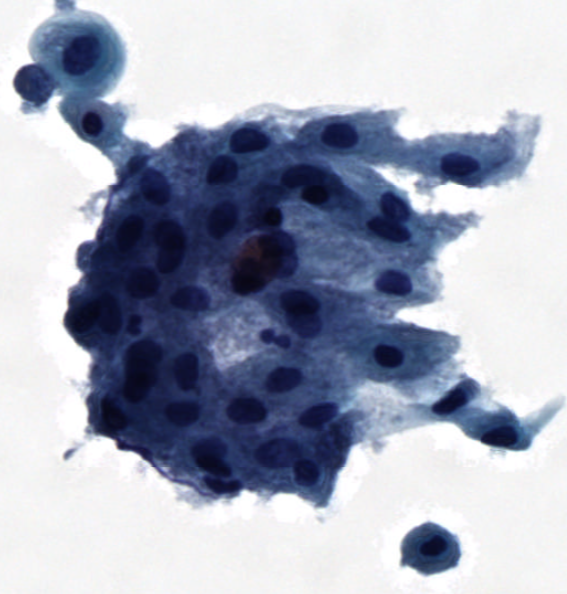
Pap test, light microscopy.
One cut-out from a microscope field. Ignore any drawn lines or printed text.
Seen here: parabasal cell(s) (category: normal cellular component).